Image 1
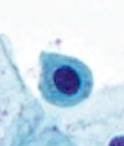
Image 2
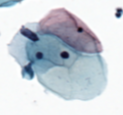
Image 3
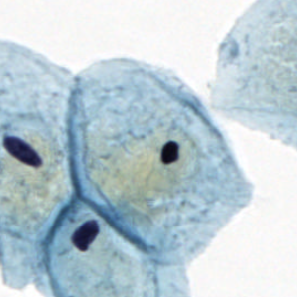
Cervical cytology, Papanicolaou stain.
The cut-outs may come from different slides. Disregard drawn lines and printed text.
Image 1: squamous metaplasia
Image 2: superficial squamous cell(s)
Image 3: superficial squamous cell(s)